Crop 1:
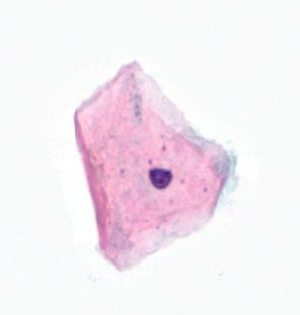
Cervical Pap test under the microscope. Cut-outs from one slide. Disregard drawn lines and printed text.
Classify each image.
This shows superficial squamous cell(s).
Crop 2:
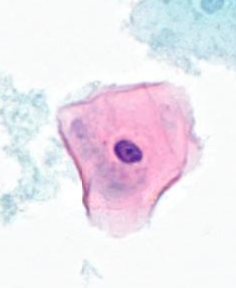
Interpretation: superficial squamous cell(s).
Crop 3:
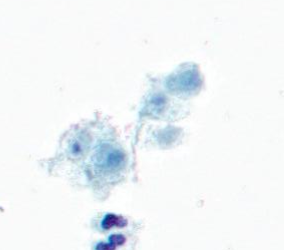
The finding here is Trichomonas vaginalis.
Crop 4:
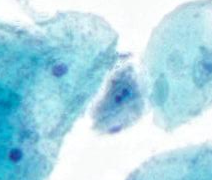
This shows Trichomonas vaginalis.
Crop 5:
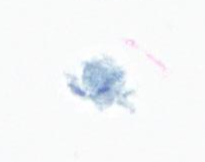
Read as Trichomonas vaginalis.
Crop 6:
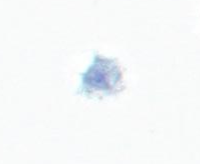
Trichomonas vaginalis.
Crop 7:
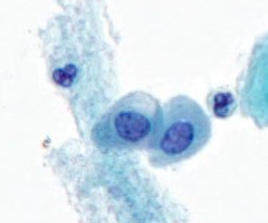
This shows parabasal cell(s).
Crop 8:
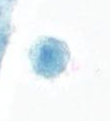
This shows Trichomonas vaginalis.